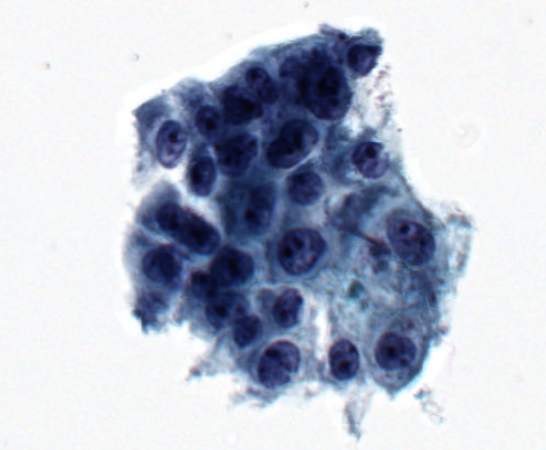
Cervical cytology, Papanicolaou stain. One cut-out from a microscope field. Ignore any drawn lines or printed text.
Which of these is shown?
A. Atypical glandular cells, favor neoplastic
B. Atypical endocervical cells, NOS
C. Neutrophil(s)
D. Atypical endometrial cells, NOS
A. Atypical glandular cells, favor neoplastic